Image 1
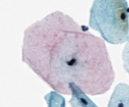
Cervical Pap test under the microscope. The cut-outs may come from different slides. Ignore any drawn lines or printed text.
Interpretation: superficial squamous cell(s).
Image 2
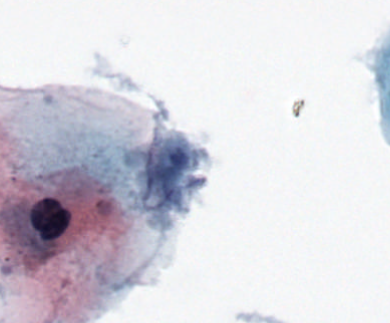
This shows Trichomonas vaginalis.
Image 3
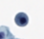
Parabasal cell(s).
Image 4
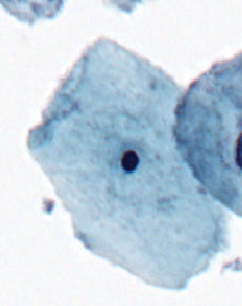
Intermediate squamous cell(s).
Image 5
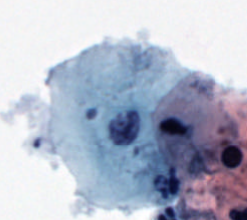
This shows intermediate squamous cell(s).
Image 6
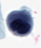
Read as low-grade squamous intraepithelial lesion (LSIL).
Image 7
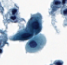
Interpretation: parabasal cell(s).
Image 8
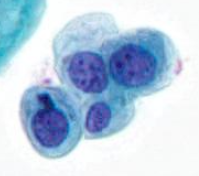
High-grade squamous intraepithelial lesion (HSIL).